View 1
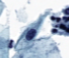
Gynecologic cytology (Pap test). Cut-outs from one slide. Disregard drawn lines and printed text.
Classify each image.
This shows squamous cell(s) with repair.
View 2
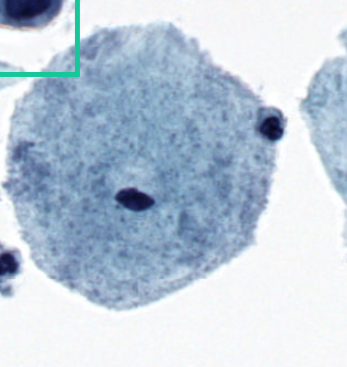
The finding here is shift in flora suggestive of bacterial vaginosis.